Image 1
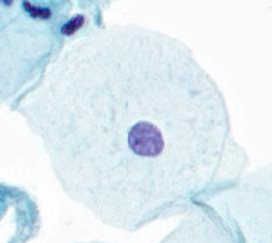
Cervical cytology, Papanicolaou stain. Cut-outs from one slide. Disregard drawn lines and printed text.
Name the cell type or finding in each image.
Seen here: intermediate squamous cell(s) (category: normal cellular component).
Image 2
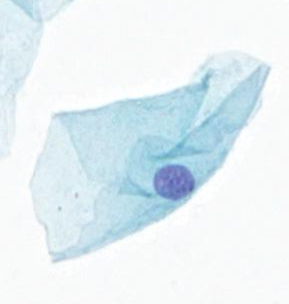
Seen here: intermediate squamous cell(s) (category: normal cellular component).
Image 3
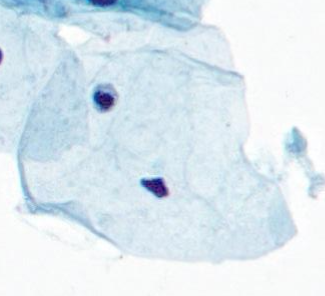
Superficial squamous cell(s). Category: normal cellular component.
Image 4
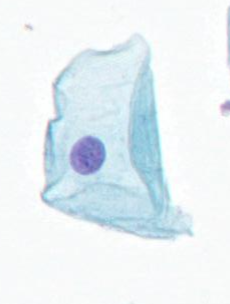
Seen here: intermediate squamous cell(s) (category: normal cellular component).
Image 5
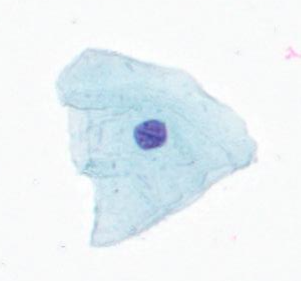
The finding here is intermediate squamous cell(s).
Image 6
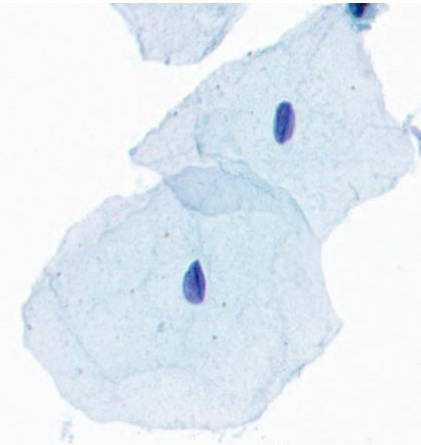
Intermediate squamous cell(s).